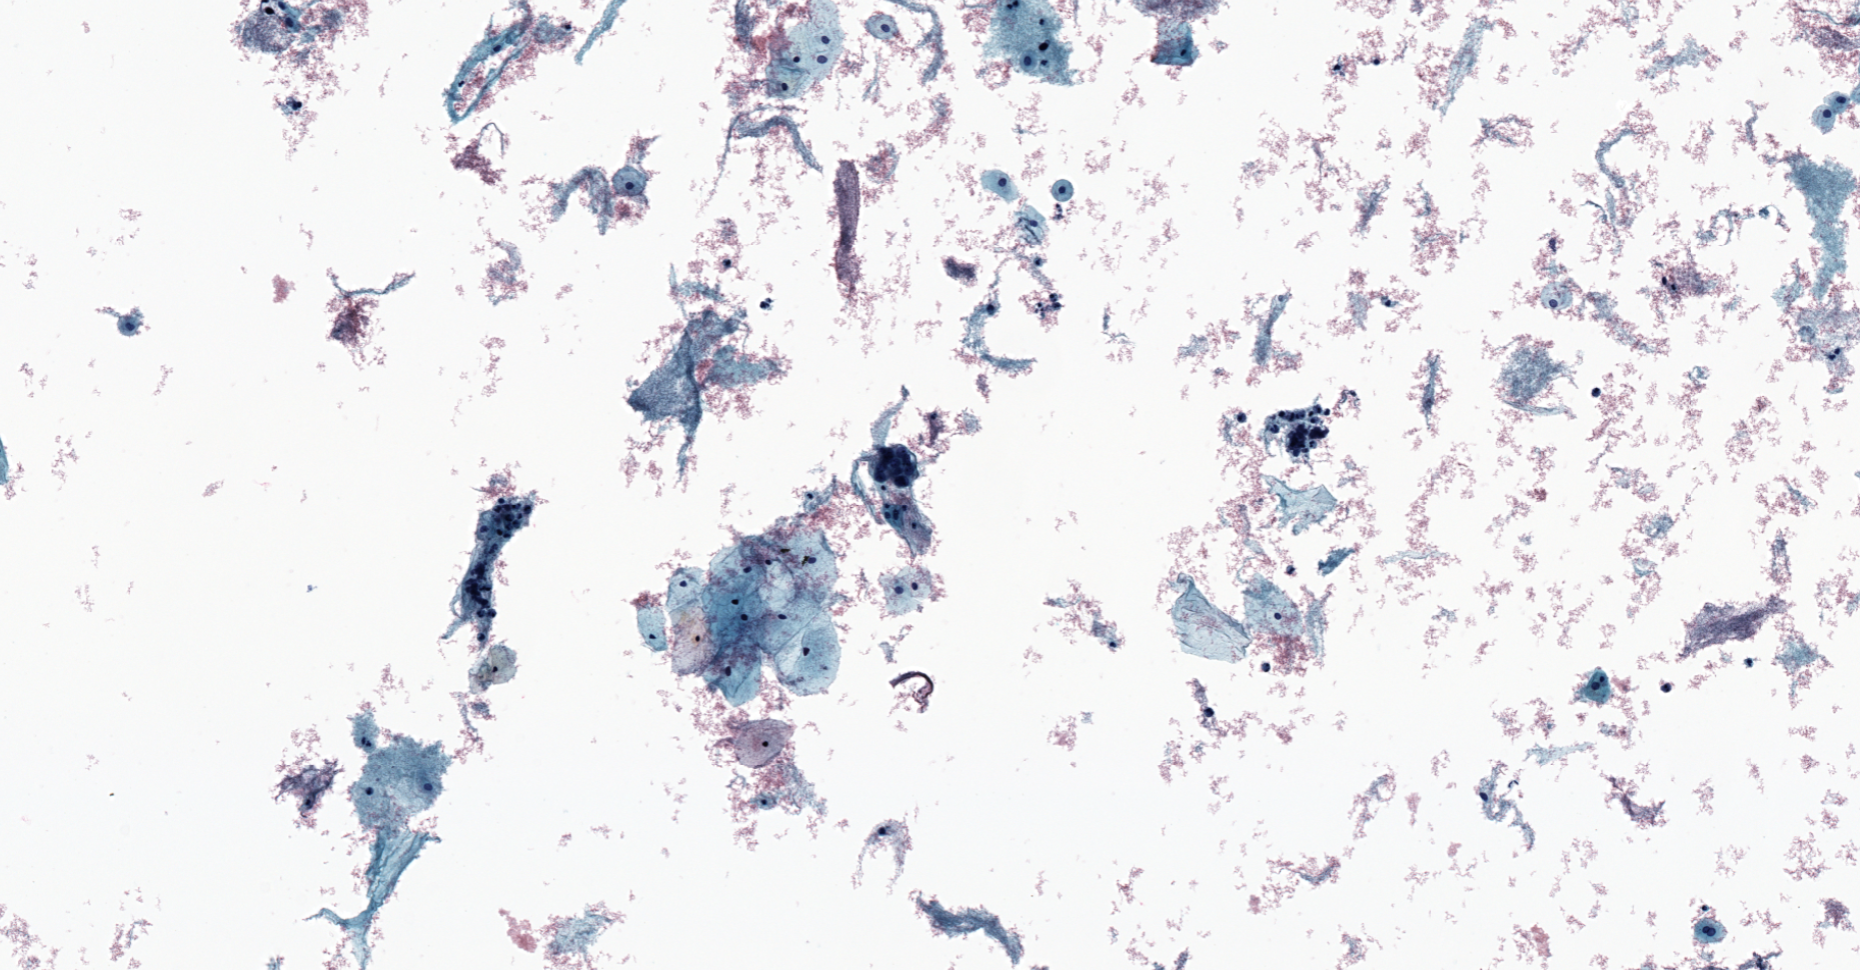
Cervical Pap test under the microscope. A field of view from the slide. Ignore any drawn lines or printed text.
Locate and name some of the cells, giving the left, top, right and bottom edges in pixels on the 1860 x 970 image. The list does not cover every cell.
- left=90, top=307, right=162, bottom=363: squamous metaplasia
- left=833, top=412, right=960, bottom=522: endocervical adenocarcinoma
- left=976, top=144, right=1040, bottom=213: squamous metaplasia
- left=1050, top=174, right=1087, bottom=219: squamous metaplasia
- left=1576, top=647, right=1634, bottom=738: squamous metaplasia
- left=1680, top=894, right=1741, bottom=951: squamous metaplasia
- left=1801, top=63, right=1852, bottom=160: squamous metaplasia